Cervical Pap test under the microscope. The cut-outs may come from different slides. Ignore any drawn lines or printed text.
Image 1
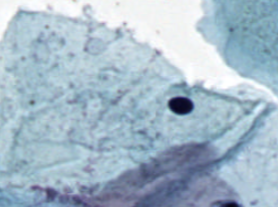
Interpretation: superficial squamous cell(s).
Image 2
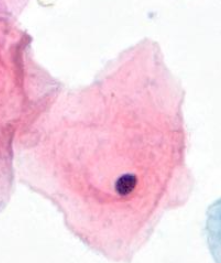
The finding here is superficial squamous cell(s).
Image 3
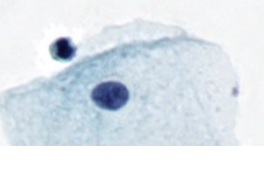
Interpretation: intermediate squamous cell(s).
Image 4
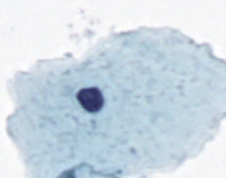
Interpretation: superficial squamous cell(s).
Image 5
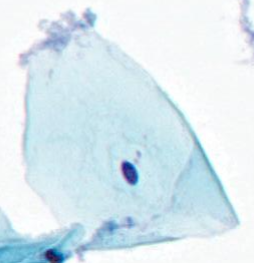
This shows superficial squamous cell(s).
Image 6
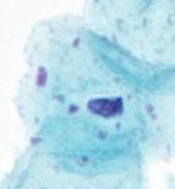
This shows superficial squamous cell(s).
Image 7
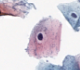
The finding here is squamous cell(s) with a perinuclear halo.
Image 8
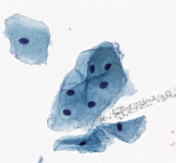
Interpretation: intermediate squamous cell(s).